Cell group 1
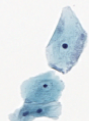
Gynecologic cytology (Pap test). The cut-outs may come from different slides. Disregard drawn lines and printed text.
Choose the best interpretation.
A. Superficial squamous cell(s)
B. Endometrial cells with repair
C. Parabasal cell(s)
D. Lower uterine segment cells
A. Superficial squamous cell(s)
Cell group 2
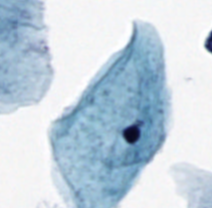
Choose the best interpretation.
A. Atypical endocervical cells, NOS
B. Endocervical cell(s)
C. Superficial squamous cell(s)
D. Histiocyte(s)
C. Superficial squamous cell(s)
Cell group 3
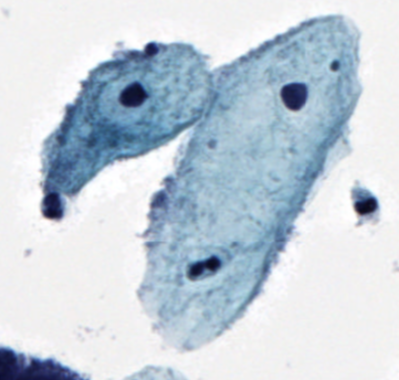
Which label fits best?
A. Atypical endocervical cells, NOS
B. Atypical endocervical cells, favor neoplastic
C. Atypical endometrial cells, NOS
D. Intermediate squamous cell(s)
D. Intermediate squamous cell(s)